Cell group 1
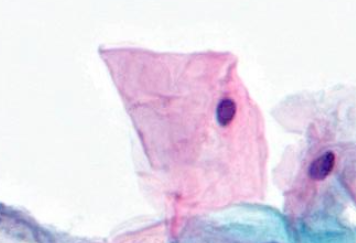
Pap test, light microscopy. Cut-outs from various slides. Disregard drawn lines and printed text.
Interpretation: superficial squamous cell(s).
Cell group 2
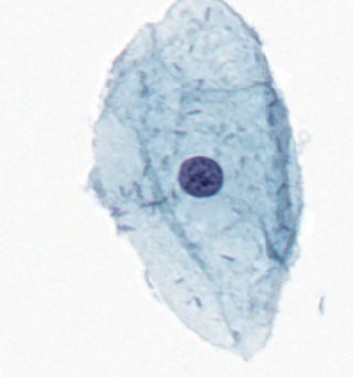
Intermediate squamous cell(s). Category: normal cellular component.
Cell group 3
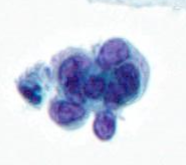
The finding here is endometrial cells.
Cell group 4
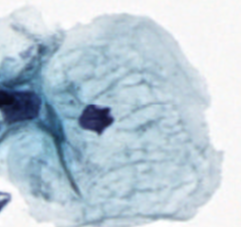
This shows superficial squamous cell(s).
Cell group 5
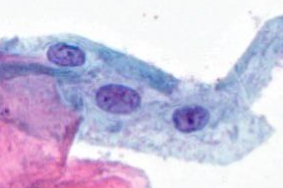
Squamous metaplasia.
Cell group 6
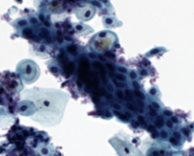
Interpretation: ASC-H.
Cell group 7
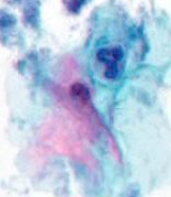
The finding here is superficial squamous cell(s).
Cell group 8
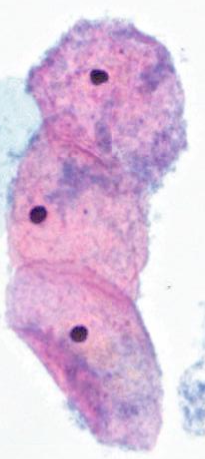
The finding here is superficial squamous cell(s).